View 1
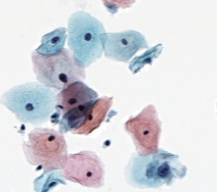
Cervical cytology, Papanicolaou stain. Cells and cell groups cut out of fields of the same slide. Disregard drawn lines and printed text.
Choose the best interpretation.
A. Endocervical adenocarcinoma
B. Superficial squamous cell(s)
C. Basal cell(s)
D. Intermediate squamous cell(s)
D. Intermediate squamous cell(s)
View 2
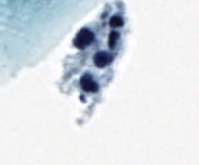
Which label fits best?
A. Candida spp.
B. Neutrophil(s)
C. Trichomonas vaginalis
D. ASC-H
B. Neutrophil(s)